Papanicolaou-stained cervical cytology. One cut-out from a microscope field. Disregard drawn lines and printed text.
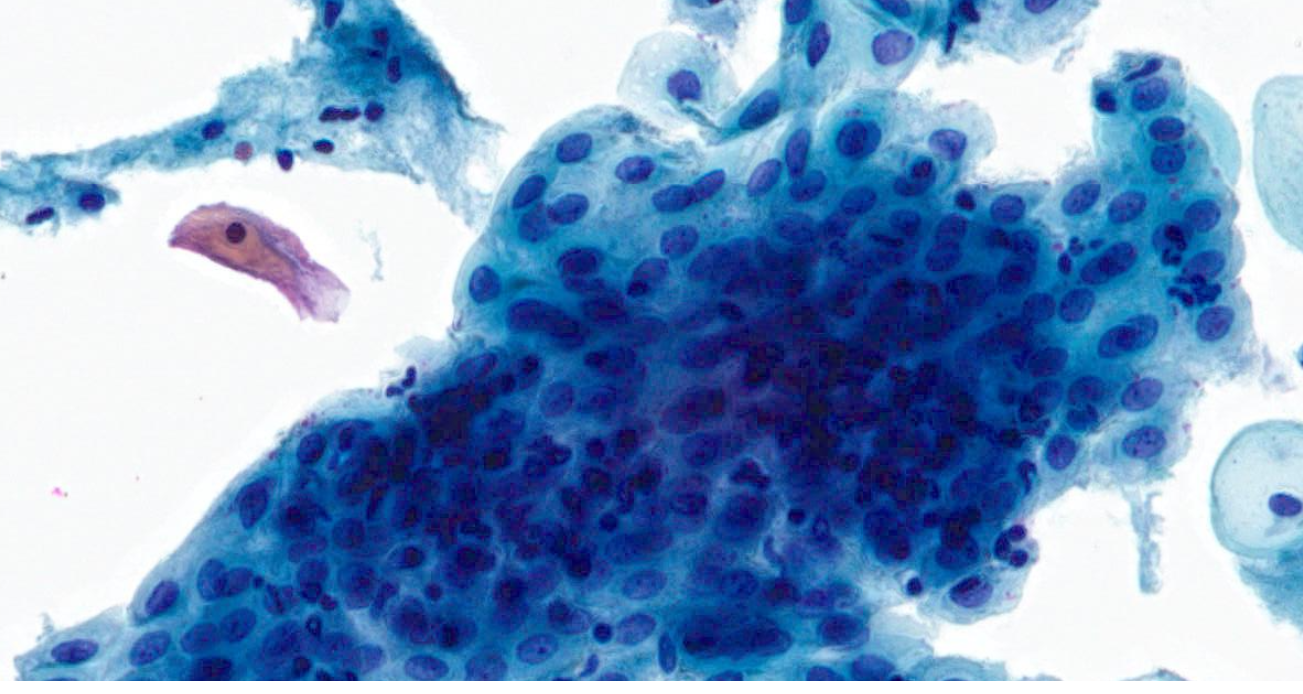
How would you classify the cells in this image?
Squamous metaplasia. Category: non-neoplastic finding.